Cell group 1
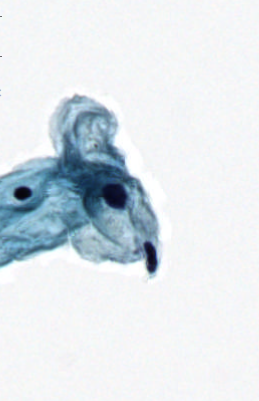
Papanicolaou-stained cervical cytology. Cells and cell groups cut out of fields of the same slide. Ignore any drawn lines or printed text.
Read as intermediate squamous cell(s).
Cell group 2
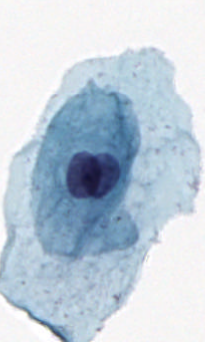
This shows intermediate squamous cell(s).
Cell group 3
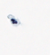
Neutrophil(s).
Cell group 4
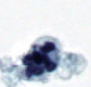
Read as neutrophil(s).
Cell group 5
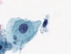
Interpretation: squamous metaplasia.
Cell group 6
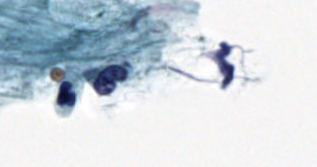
The finding here is neutrophil(s).